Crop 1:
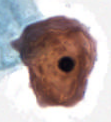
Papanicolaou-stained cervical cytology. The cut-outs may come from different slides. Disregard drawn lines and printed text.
This shows superficial squamous cell(s).
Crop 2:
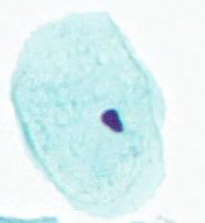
Seen here: superficial squamous cell(s) (category: normal cellular component).
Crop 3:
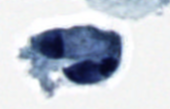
Read as endocervical glandular cell(s).
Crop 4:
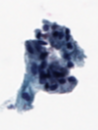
Seen here: endocervical glandular cell(s) (category: normal cellular component).
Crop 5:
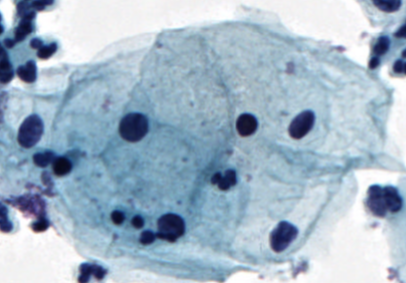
Intermediate squamous cell(s).
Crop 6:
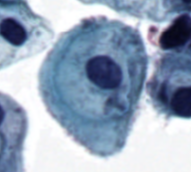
The finding here is ASC-US.
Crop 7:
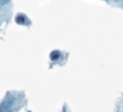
Seen here: Trichomonas vaginalis (category: organism).
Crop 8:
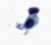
The finding here is endocervical glandular cell(s).